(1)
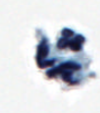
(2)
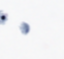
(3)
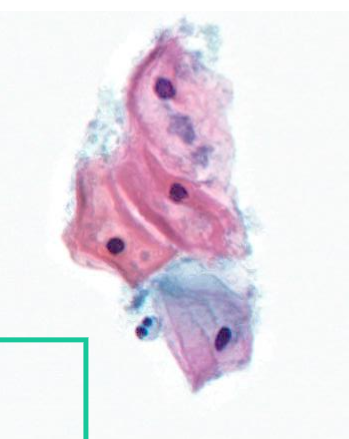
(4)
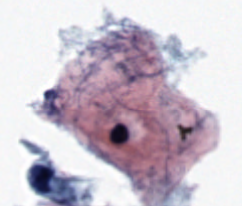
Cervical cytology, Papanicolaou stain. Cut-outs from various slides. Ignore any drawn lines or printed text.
Image 1: polymorphonuclear neutrophil(s)
Image 2: Trichomonas vaginalis
Image 3: superficial squamous cell(s)
Image 4: superficial squamous cell(s)